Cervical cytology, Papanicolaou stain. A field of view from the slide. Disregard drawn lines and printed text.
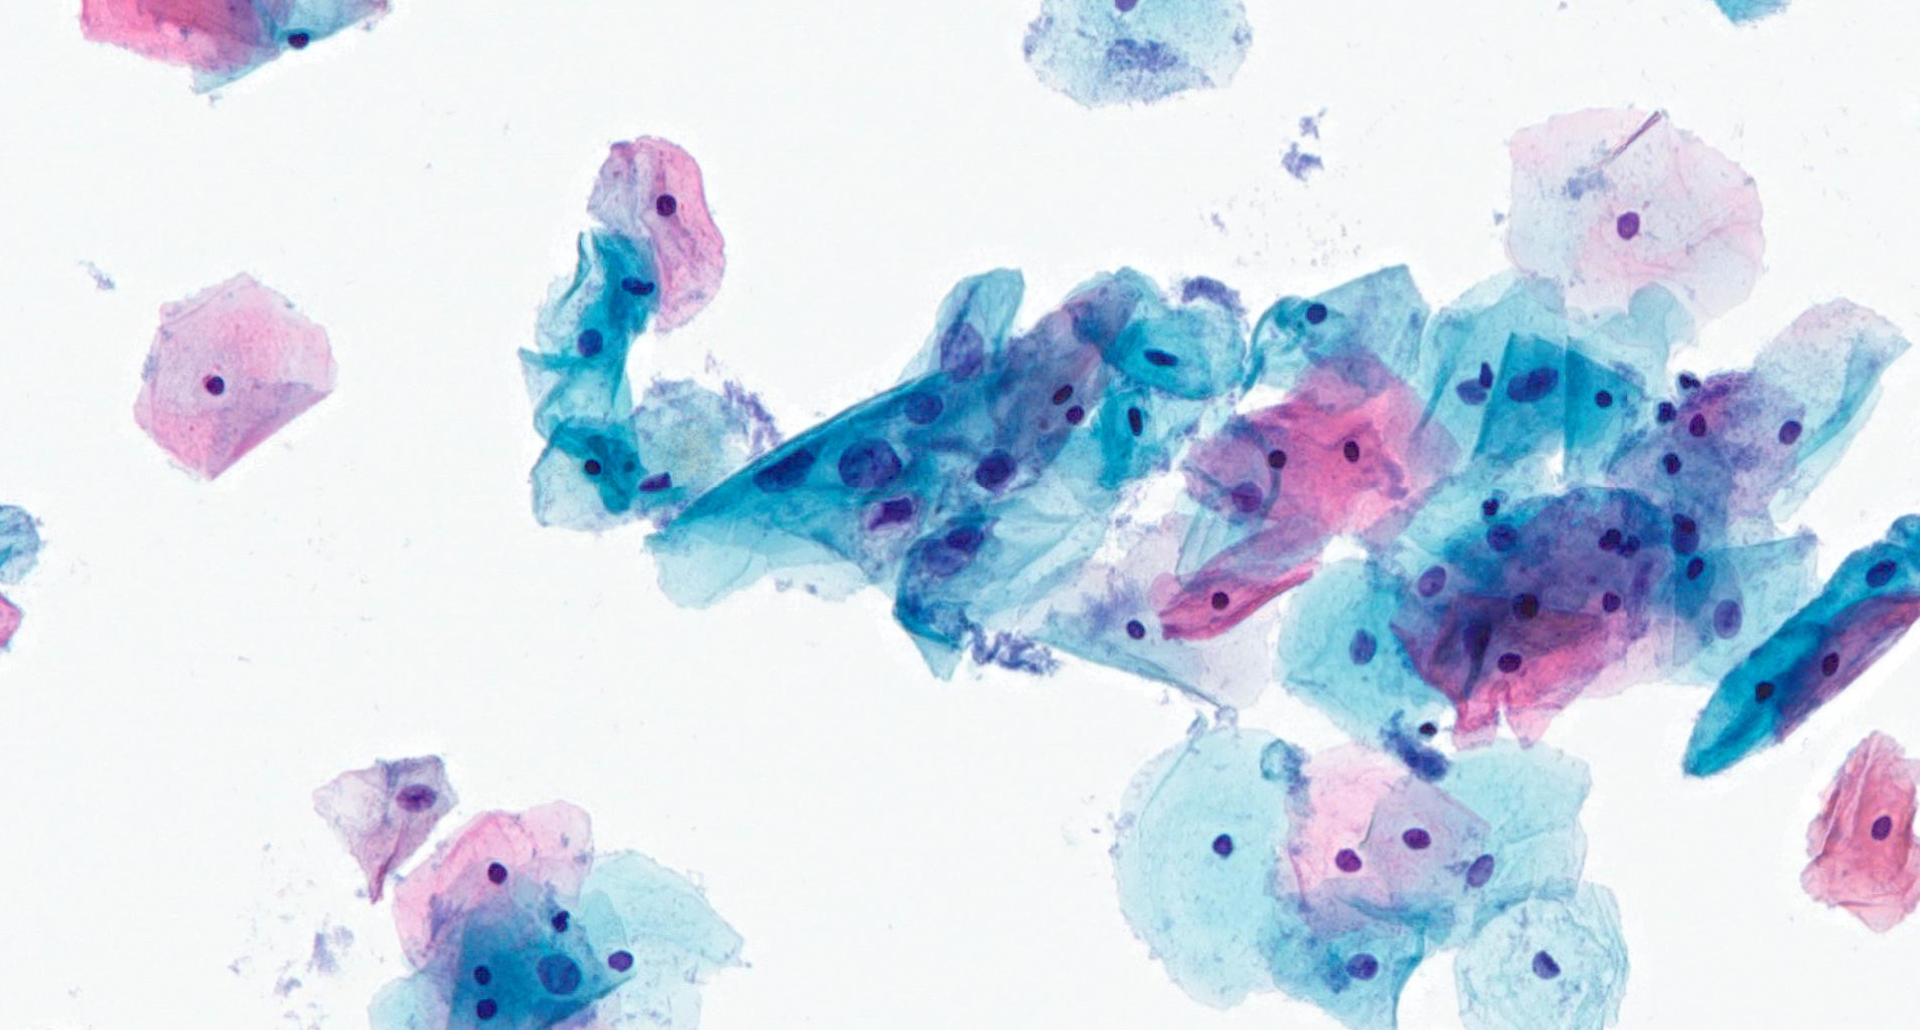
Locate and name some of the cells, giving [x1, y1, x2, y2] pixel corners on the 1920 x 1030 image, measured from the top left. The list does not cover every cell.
1. Superficial squamous cell(s): [99, 248, 368, 541]
2. Intermediate squamous cell(s): [289, 744, 476, 915]
3. ASC-US: [632, 266, 1108, 633]
4. Superficial squamous cell(s): [1475, 81, 1784, 338]